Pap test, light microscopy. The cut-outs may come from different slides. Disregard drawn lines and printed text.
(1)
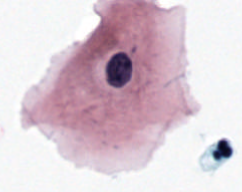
Superficial squamous cell(s). Category: normal cellular component.
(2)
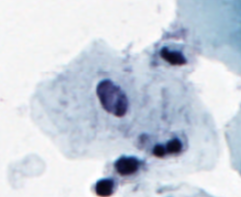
Interpretation: intermediate squamous cell(s).
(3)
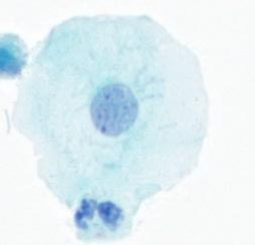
Read as intermediate squamous cell(s).
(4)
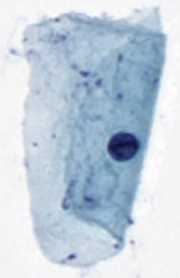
This shows intermediate squamous cell(s).